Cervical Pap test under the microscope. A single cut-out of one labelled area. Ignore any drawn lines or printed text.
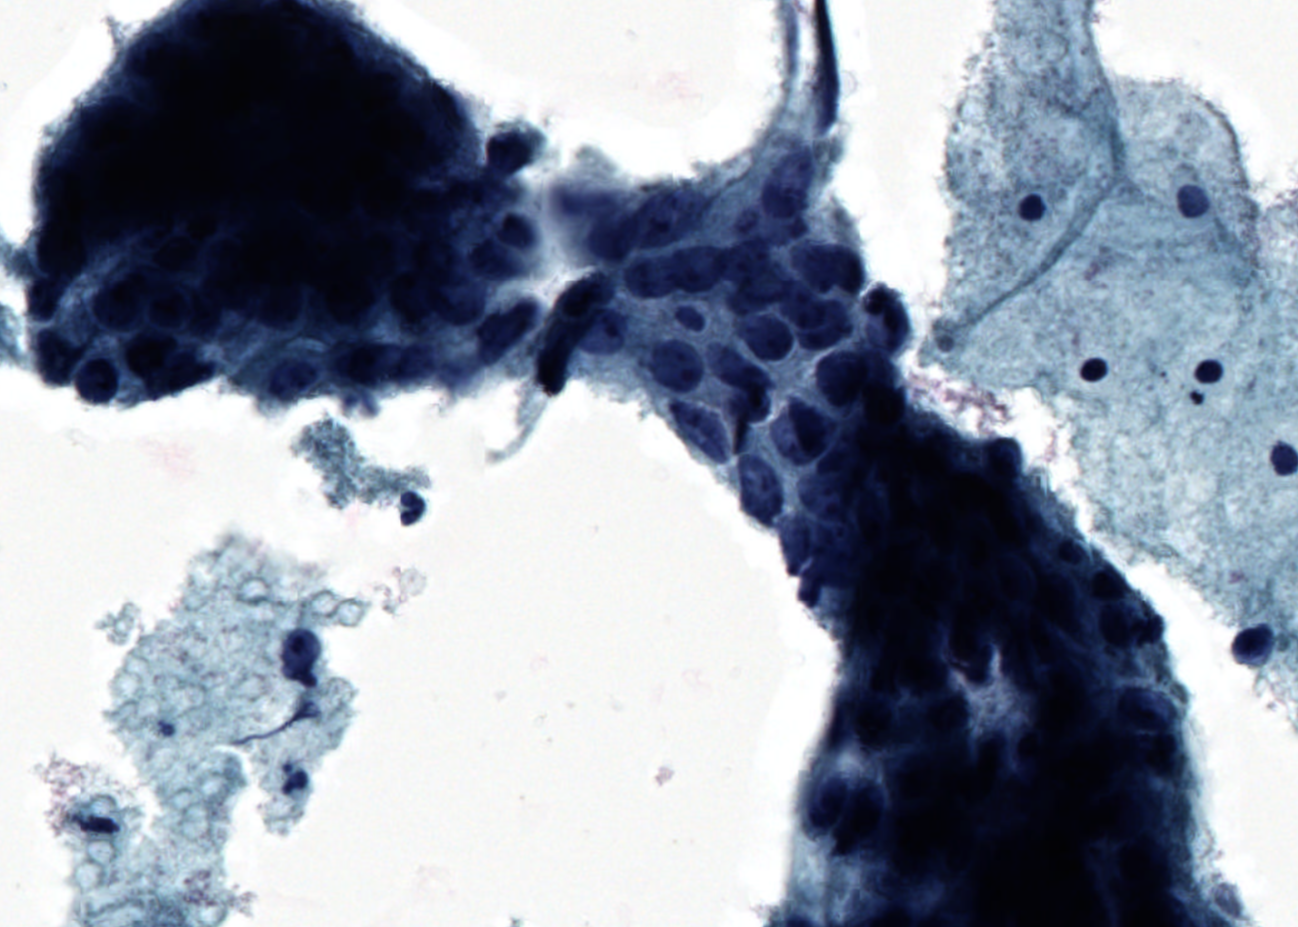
The finding here is endometrial cells.